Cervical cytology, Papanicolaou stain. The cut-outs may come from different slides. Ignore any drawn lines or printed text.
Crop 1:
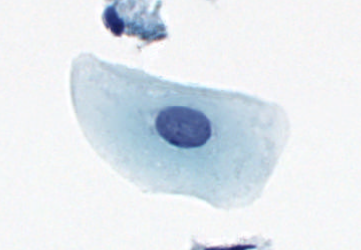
Read as intermediate squamous cell(s).
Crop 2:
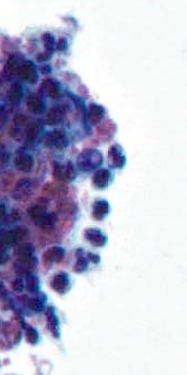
The finding here is polymorphonuclear neutrophil(s).